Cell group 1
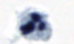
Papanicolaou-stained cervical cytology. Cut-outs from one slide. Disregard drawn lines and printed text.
This shows polymorphonuclear neutrophil(s).
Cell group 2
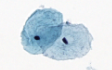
The finding here is superficial squamous cell(s).
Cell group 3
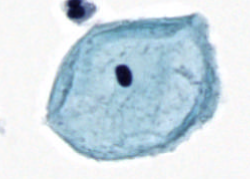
The finding here is superficial squamous cell(s).
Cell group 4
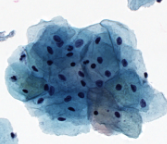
Seen here: superficial squamous cell(s) (category: normal cellular component).
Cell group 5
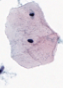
Superficial squamous cell(s).